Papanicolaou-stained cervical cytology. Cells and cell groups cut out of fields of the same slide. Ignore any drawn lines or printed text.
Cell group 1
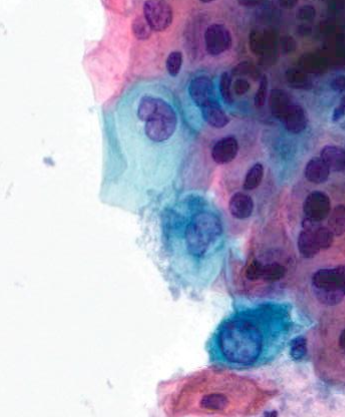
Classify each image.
Interpretation: LSIL.
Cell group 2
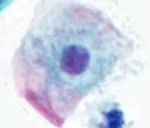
This shows Gardnerella vaginalis.
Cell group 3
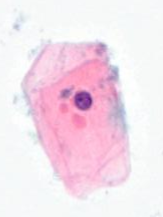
Superficial squamous cell(s).
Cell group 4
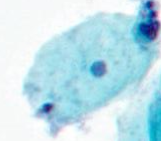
Superficial squamous cell(s).
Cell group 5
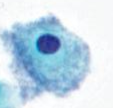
Gardnerella vaginalis.